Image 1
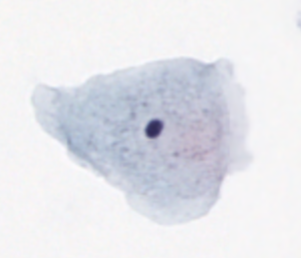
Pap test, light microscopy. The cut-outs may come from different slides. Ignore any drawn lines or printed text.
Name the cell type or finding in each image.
Interpretation: superficial squamous cell(s).
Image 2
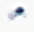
Polymorphonuclear neutrophil(s).
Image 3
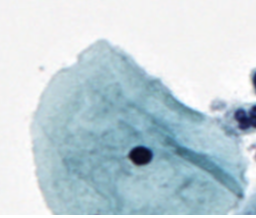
The finding here is superficial squamous cell(s).
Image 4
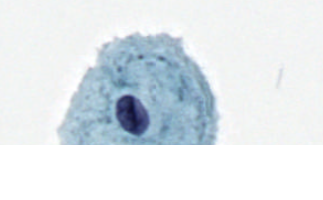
Seen here: intermediate squamous cell(s) (category: normal cellular component).
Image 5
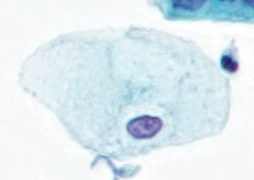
The finding here is intermediate squamous cell(s).
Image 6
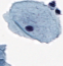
Seen here: intermediate squamous cell(s) (category: normal cellular component).
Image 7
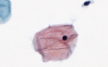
Superficial squamous cell(s). Category: normal cellular component.
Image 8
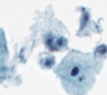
The finding here is Trichomonas vaginalis.